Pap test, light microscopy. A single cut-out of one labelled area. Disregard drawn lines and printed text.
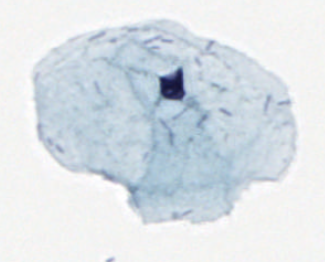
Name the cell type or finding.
Superficial squamous cell(s).